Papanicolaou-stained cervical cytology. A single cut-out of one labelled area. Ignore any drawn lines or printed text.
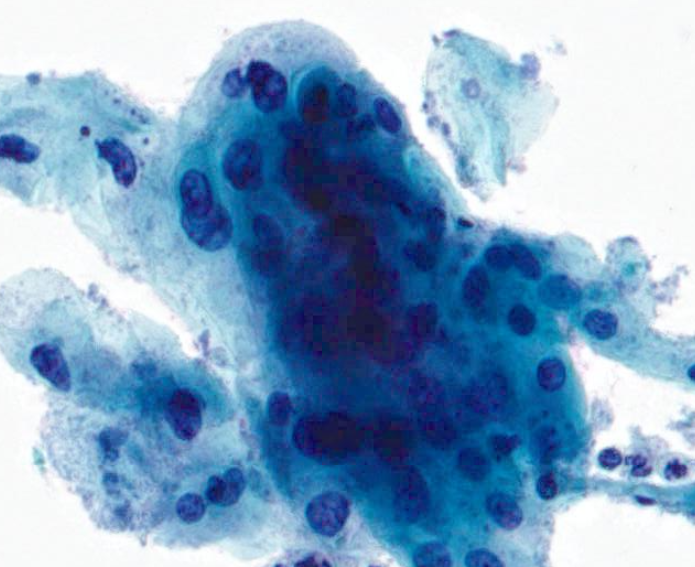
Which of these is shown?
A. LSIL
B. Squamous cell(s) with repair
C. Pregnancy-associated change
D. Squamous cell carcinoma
A. LSIL